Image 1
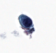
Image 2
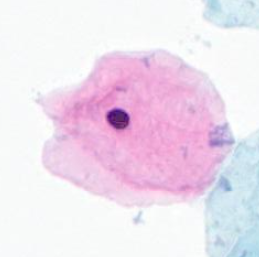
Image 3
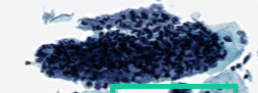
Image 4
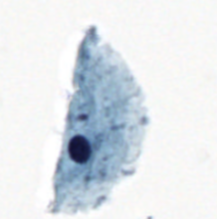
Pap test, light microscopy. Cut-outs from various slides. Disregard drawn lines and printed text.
Image 1: ASC-H
Image 2: superficial squamous cell(s)
Image 3: neutrophil(s)
Image 4: intermediate squamous cell(s)